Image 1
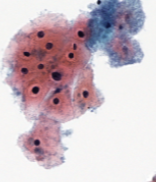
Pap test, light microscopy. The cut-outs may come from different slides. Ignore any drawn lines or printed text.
Shift in flora suggestive of bacterial vaginosis. Category: organism.
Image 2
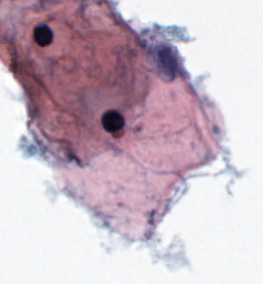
Superficial squamous cell(s).
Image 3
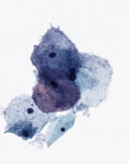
Seen here: shift in flora suggestive of bacterial vaginosis (category: organism).